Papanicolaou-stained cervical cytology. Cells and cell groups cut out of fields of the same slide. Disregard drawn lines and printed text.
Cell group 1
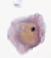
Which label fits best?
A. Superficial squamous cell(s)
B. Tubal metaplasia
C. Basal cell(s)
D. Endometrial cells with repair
A. Superficial squamous cell(s)
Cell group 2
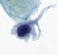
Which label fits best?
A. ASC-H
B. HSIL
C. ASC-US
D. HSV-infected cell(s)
B. HSIL